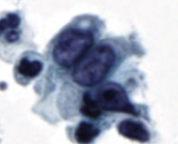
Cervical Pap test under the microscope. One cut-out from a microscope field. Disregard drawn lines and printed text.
Interpretation: atypical squamous cells, cannot exclude HSIL (ASC-H).